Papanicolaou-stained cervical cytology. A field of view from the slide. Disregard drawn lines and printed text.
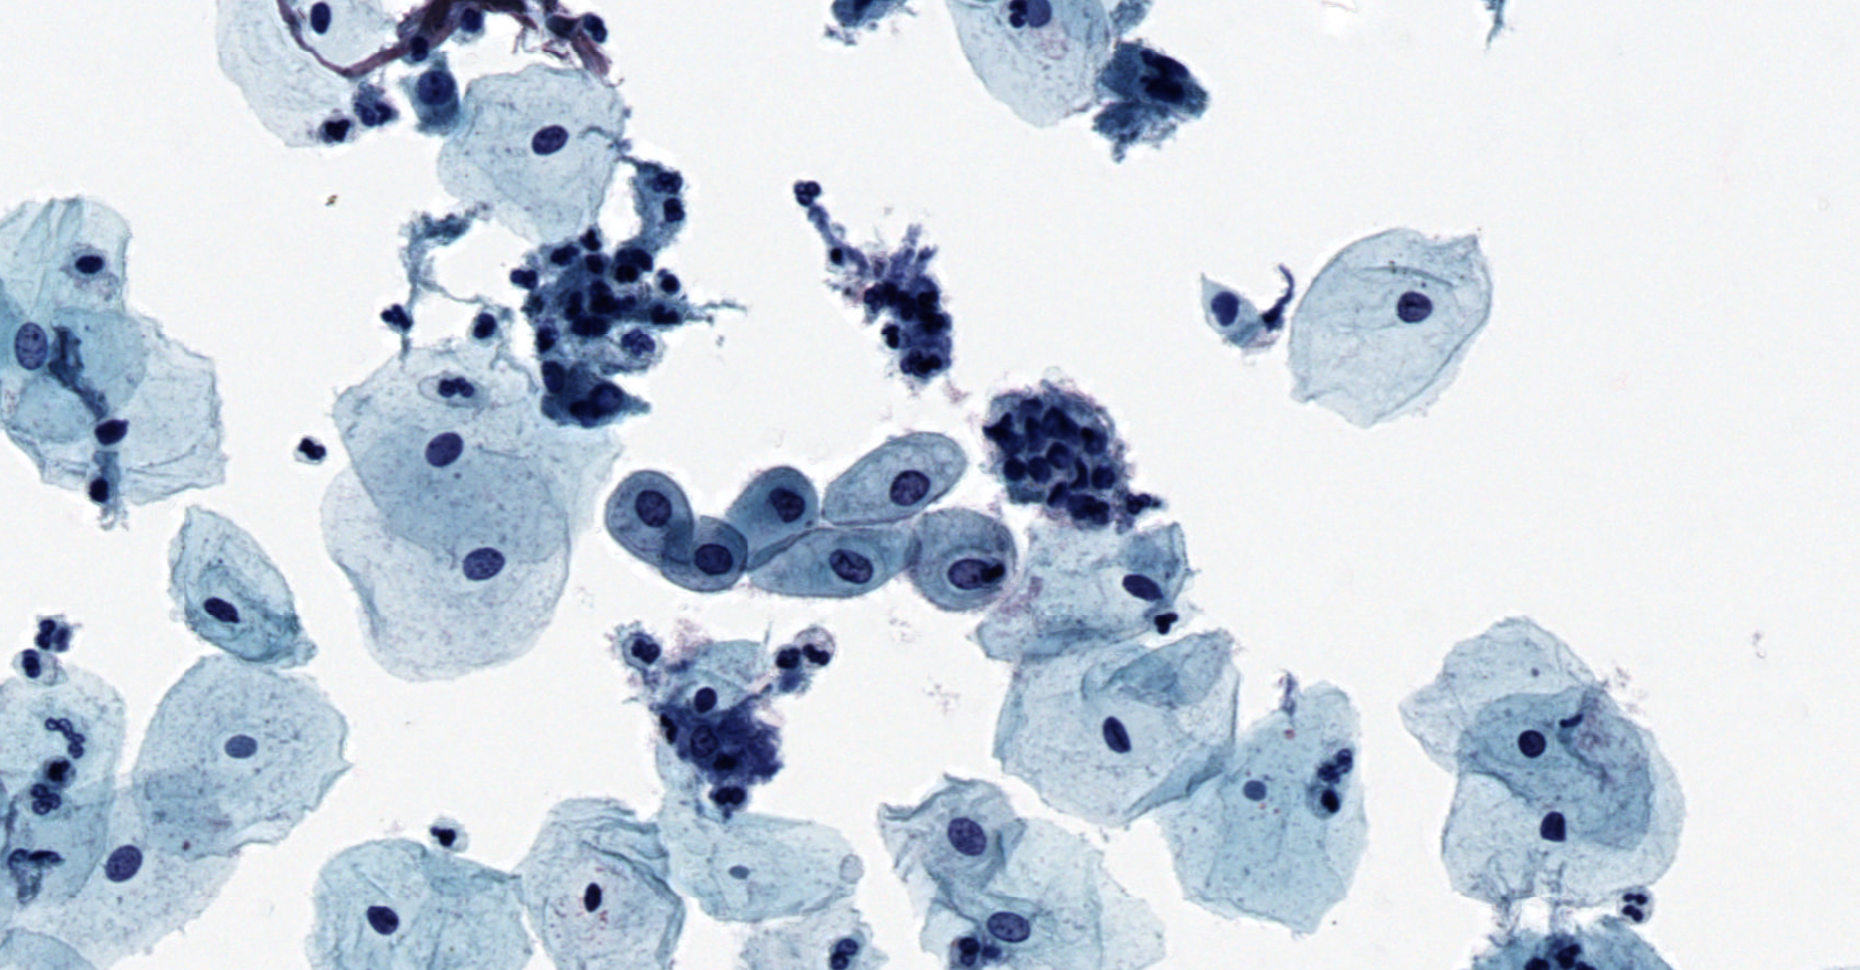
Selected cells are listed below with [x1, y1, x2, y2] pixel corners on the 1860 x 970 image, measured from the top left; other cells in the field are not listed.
- [323, 340, 575, 694]: intermediate squamous cell(s)
- [336, 799, 909, 970]: superficial squamous cell(s)
- [581, 425, 1084, 641]: squamous metaplasia
- [1278, 191, 1565, 477]: intermediate squamous cell(s)
- [1410, 606, 1799, 958]: superficial squamous cell(s)